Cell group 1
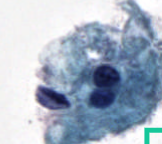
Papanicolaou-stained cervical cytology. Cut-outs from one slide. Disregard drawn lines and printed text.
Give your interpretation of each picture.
Interpretation: intermediate squamous cell(s).
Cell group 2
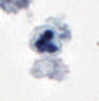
Neutrophil(s).
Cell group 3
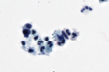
Interpretation: neutrophil(s).
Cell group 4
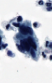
This shows atypical glandular cells, favor neoplastic (AGC-FN).